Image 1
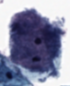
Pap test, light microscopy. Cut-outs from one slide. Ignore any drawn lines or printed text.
Interpretation: Gardnerella vaginalis (shift in flora suggestive of bacterial vaginosis).
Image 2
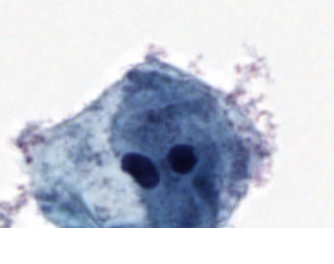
Seen here: Gardnerella vaginalis (shift in flora suggestive of bacterial vaginosis) (category: organism).
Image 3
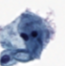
Gardnerella vaginalis (shift in flora suggestive of bacterial vaginosis).
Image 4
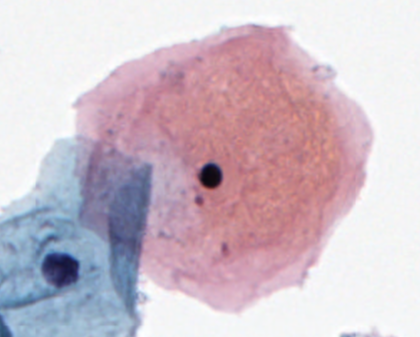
This shows superficial squamous cell(s).